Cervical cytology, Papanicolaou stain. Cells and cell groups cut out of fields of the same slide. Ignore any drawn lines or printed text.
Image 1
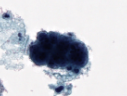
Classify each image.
Read as atypical endocervical cells, favor neoplastic.
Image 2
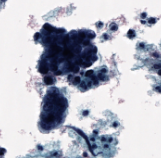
Seen here: atypical glandular cells, favor neoplastic (AGC-FN) (category: epithelial cell abnormality, glandular).
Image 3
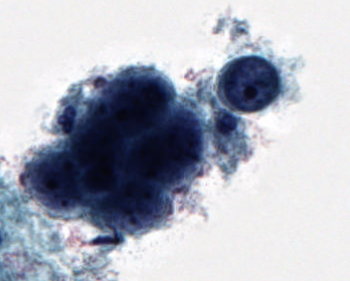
Interpretation: adenocarcinoma, NOS.
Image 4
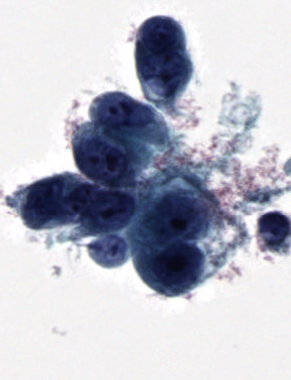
Adenocarcinoma, NOS. Category: epithelial cell abnormality, glandular.
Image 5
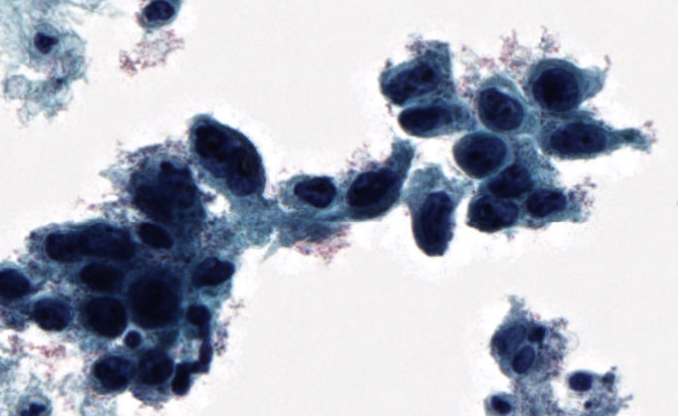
Seen here: atypical glandular cells, favor neoplastic (AGC-FN) (category: epithelial cell abnormality, glandular).